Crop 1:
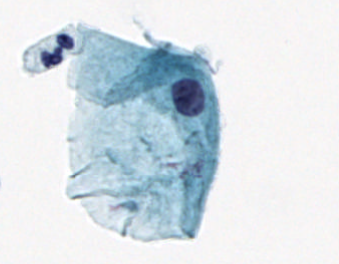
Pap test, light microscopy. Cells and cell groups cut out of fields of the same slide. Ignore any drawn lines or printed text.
Interpretation: intermediate squamous cell(s).
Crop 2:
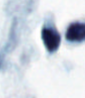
The finding here is polymorphonuclear neutrophil(s).
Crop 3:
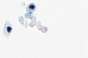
Polymorphonuclear neutrophil(s).
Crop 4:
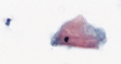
Interpretation: superficial squamous cell(s).
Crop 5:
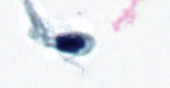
Polymorphonuclear neutrophil(s).
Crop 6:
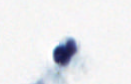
Read as polymorphonuclear neutrophil(s).
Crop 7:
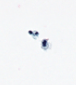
Polymorphonuclear neutrophil(s).
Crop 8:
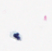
The finding here is polymorphonuclear neutrophil(s).